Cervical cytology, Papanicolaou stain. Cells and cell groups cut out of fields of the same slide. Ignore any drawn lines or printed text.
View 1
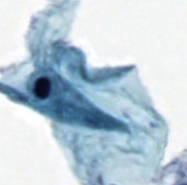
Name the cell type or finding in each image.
The finding here is superficial squamous cell(s).
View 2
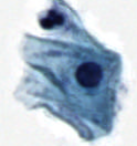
Interpretation: intermediate squamous cell(s).
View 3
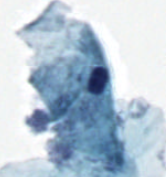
Seen here: superficial squamous cell(s) (category: normal cellular component).
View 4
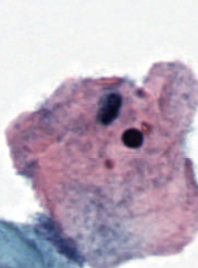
Interpretation: superficial squamous cell(s).